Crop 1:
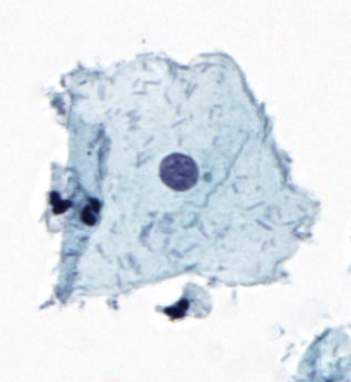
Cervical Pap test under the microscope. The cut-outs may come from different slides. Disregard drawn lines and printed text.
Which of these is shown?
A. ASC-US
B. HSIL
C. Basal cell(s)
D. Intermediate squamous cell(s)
D. Intermediate squamous cell(s)
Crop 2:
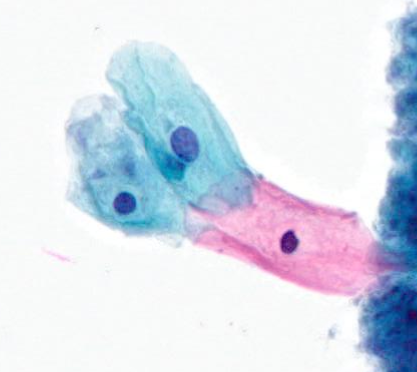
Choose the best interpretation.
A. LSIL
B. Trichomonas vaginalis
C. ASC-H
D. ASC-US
B. Trichomonas vaginalis